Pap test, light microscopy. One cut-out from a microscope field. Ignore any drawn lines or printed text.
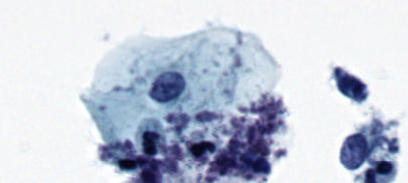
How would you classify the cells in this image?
Intermediate squamous cell(s). Category: normal cellular component.